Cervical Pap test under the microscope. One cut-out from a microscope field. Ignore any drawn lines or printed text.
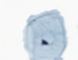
Read as superficial squamous cell(s).